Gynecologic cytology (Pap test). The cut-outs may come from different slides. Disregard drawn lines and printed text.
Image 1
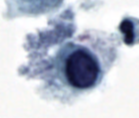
Read as atypical squamous cells, cannot exclude HSIL (ASC-H).
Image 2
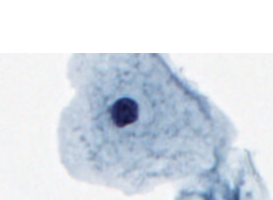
Seen here: intermediate squamous cell(s) (category: normal cellular component).
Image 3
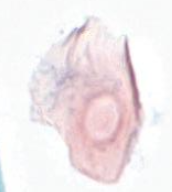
Superficial squamous cell(s). Category: normal cellular component.
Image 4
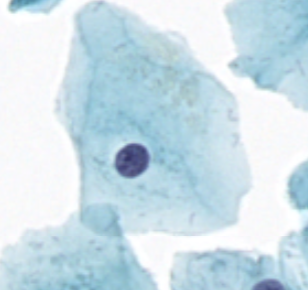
Interpretation: intermediate squamous cell(s).
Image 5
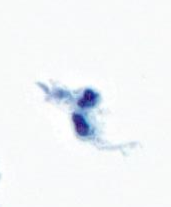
Polymorphonuclear neutrophil(s).
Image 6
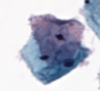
Superficial squamous cell(s). Category: normal cellular component.